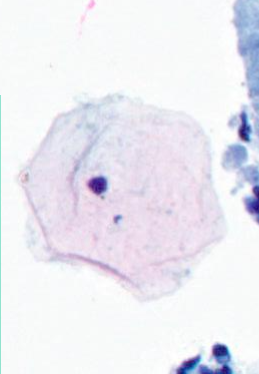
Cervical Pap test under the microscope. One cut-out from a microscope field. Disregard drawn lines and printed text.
Interpretation: superficial squamous cell(s).